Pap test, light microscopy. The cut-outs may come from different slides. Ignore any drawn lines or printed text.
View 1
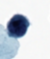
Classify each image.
Read as atypical glandular cells, favor neoplastic (AGC-FN).
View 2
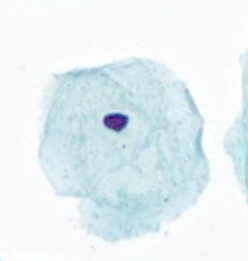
The finding here is superficial squamous cell(s).
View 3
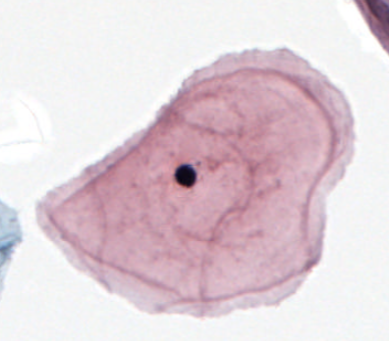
Seen here: superficial squamous cell(s) (category: normal cellular component).
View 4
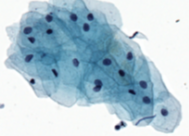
Read as superficial squamous cell(s).